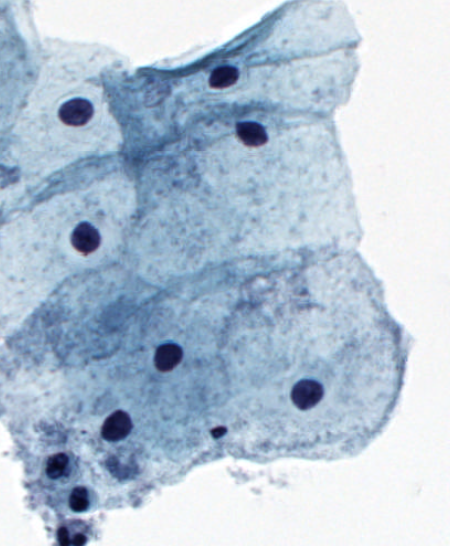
Cervical Pap test under the microscope.
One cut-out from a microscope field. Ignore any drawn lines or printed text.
Finding: Gardnerella vaginalis
Category: organism